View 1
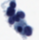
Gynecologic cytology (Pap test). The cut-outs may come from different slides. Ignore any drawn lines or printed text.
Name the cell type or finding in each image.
Read as HSIL.
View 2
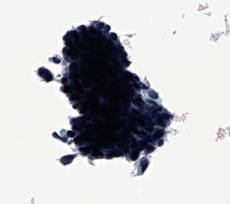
Seen here: HSIL (category: epithelial cell abnormality, squamous).
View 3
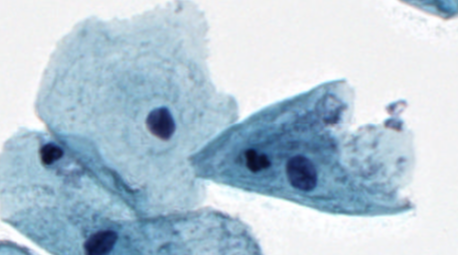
Read as intermediate squamous cell(s).